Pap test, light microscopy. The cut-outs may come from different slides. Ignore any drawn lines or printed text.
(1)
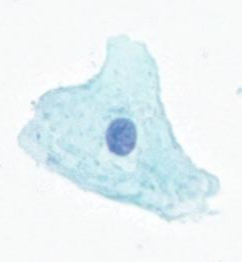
The finding here is intermediate squamous cell(s).
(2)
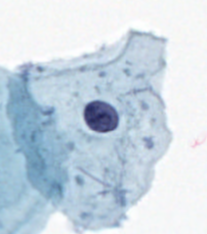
Read as intermediate squamous cell(s).
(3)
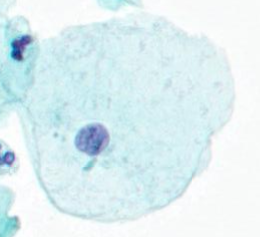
The finding here is intermediate squamous cell(s).
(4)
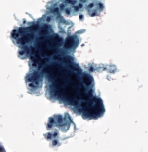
Seen here: high-grade squamous intraepithelial lesion (HSIL) (category: epithelial cell abnormality, squamous).
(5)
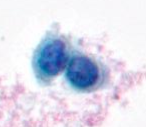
Interpretation: high-grade squamous intraepithelial lesion (HSIL).